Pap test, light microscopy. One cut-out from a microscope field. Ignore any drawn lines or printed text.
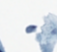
Trichomonas vaginalis.